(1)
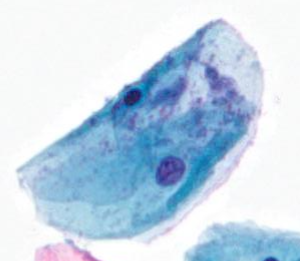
Cervical Pap test under the microscope.
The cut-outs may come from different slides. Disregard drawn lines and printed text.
Read as shift in flora suggestive of bacterial vaginosis.
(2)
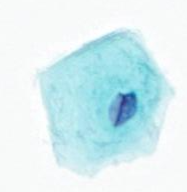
Intermediate squamous cell(s).
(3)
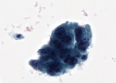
The finding here is high-grade squamous intraepithelial lesion (HSIL).
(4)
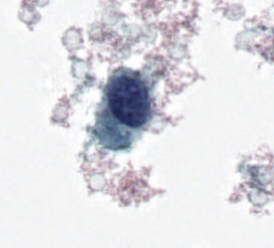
This shows atypical glandular cells, not otherwise specified (AGC-NOS).
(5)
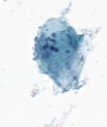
Seen here: shift in flora suggestive of bacterial vaginosis (category: organism).
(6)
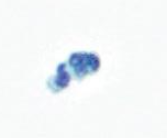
The finding here is neutrophil(s).
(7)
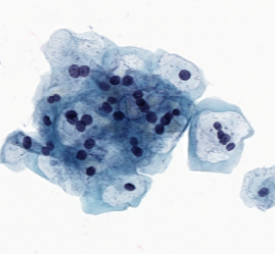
The finding here is atypical squamous cells of undetermined significance (ASC-US).
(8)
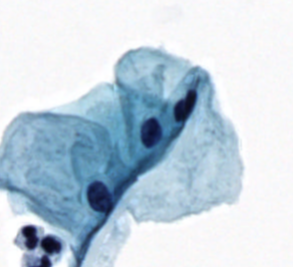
Interpretation: intermediate squamous cell(s).